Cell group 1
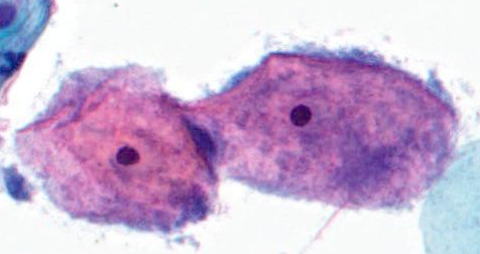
Papanicolaou-stained cervical cytology.
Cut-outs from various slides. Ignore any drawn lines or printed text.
Shift in flora suggestive of bacterial vaginosis. Category: organism.
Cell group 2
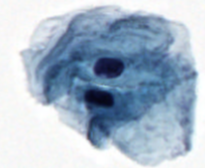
Read as intermediate squamous cell(s).
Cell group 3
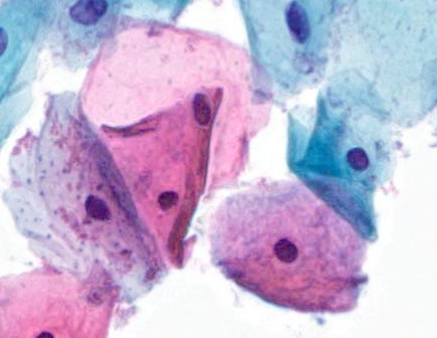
This shows superficial squamous cell(s).
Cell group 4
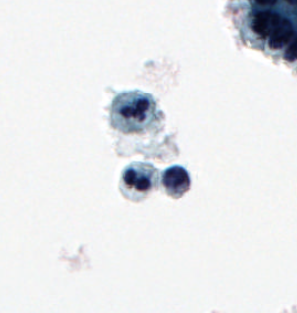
This shows neutrophil(s).
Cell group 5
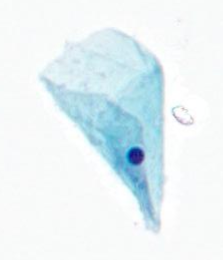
Superficial squamous cell(s).
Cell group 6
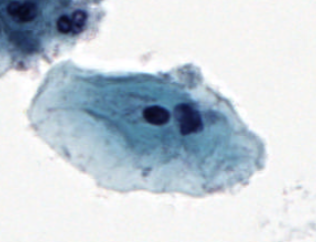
Superficial squamous cell(s).